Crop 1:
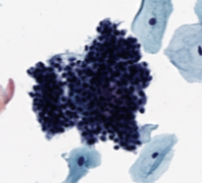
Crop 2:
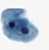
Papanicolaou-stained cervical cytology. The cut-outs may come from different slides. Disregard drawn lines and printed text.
Crop 1: endocervical glandular cell(s)
Crop 2: squamous metaplasia